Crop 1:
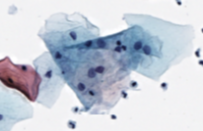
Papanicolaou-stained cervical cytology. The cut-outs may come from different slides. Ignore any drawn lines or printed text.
Seen here: intermediate squamous cell(s) (category: normal cellular component).
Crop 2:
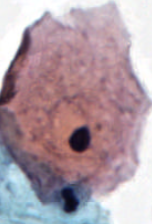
This shows superficial squamous cell(s).
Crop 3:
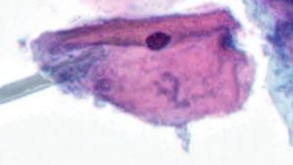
Interpretation: superficial squamous cell(s).